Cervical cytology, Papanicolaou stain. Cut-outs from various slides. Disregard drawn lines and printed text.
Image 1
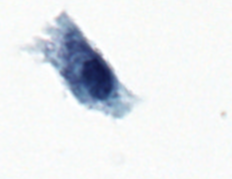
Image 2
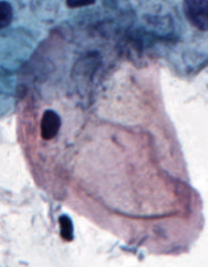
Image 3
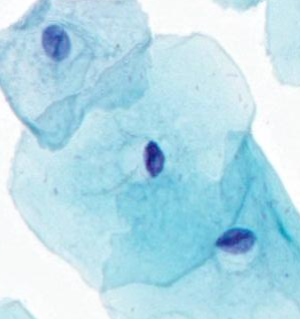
Image 1: parabasal cell(s)
Image 2: superficial squamous cell(s)
Image 3: intermediate squamous cell(s)